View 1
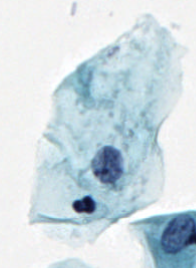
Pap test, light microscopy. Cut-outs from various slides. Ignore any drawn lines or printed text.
{"finding": "intermediate squamous cell(s)", "category": "normal cellular component"}
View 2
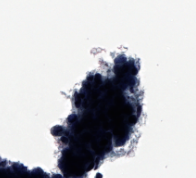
{"finding": "HSIL", "category": "epithelial cell abnormality, squamous"}
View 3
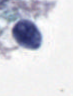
{"finding": "histiocyte(s)"}
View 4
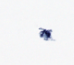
{"finding": "neutrophil(s)"}
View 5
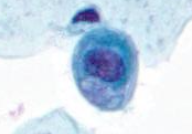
{"finding": "squamous metaplasia", "category": "non-neoplastic finding"}